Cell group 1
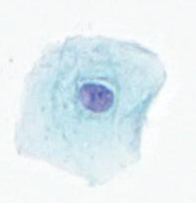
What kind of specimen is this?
Gynecologic cytology (Pap test).
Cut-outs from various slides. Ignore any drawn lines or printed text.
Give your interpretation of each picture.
Intermediate squamous cell(s).
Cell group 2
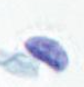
Read as lymphocyte(s).
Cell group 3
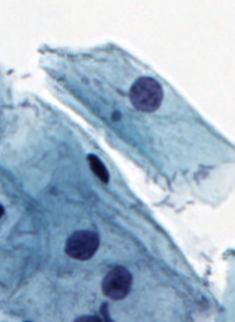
Seen here: intermediate squamous cell(s) (category: normal cellular component).
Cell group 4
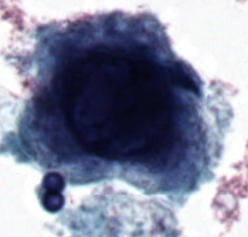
Read as cell(s) infected with herpes simplex virus (HSV).
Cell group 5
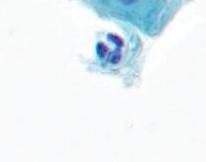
The finding here is polymorphonuclear neutrophil(s).
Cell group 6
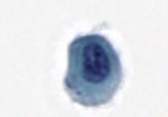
ASC-H.
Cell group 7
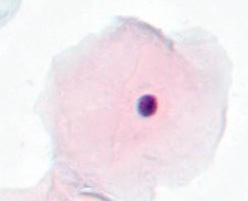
Interpretation: superficial squamous cell(s).
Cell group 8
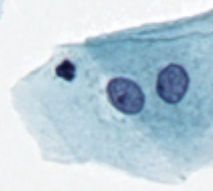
Intermediate squamous cell(s).